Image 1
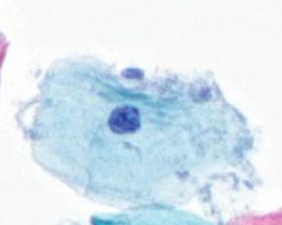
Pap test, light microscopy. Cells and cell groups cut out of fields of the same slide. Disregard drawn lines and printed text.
Finding: intermediate squamous cell(s)
Category: normal cellular component
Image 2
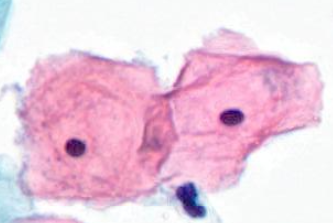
Finding: superficial squamous cell(s)
Category: normal cellular component
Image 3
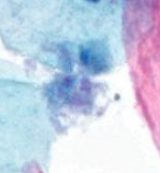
Finding: Trichomonas vaginalis
Category: organism
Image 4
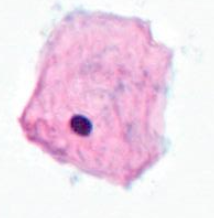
Finding: superficial squamous cell(s)
Category: normal cellular component
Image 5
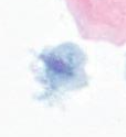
Finding: Trichomonas vaginalis
Category: organism